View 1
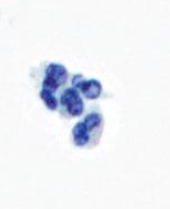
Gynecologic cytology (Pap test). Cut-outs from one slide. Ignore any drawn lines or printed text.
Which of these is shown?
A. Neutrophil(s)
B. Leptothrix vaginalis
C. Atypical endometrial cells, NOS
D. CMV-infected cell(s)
A. Neutrophil(s)
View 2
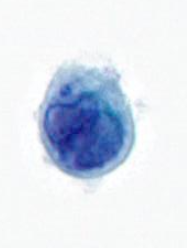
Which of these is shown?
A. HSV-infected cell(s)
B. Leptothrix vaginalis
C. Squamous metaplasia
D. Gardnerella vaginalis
A. HSV-infected cell(s)
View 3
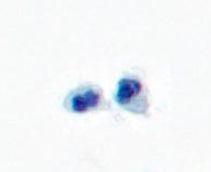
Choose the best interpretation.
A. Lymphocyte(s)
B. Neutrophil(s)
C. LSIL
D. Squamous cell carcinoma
B. Neutrophil(s)